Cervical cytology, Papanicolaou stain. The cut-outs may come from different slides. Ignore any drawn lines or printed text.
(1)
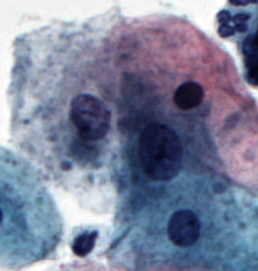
{"finding": "intermediate squamous cell(s)", "category": "normal cellular component"}
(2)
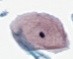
{"finding": "superficial squamous cell(s)", "category": "normal cellular component"}